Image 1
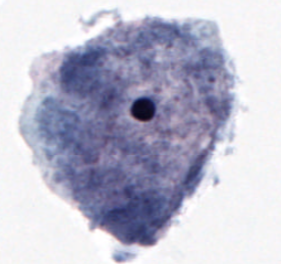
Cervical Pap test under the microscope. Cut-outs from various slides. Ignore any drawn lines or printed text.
Finding: Gardnerella vaginalis
Category: organism
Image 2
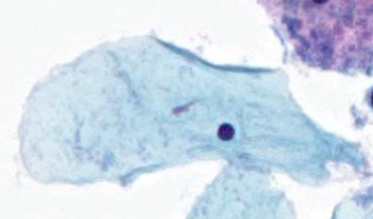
Finding: superficial squamous cell(s)
Category: normal cellular component
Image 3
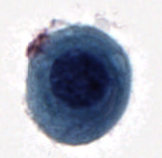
Finding: parabasal cell(s)
Category: normal cellular component
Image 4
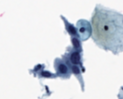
Finding: squamous metaplasia
Category: non-neoplastic finding
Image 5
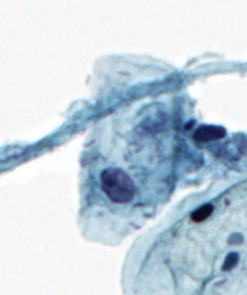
Finding: intermediate squamous cell(s)
Category: normal cellular component
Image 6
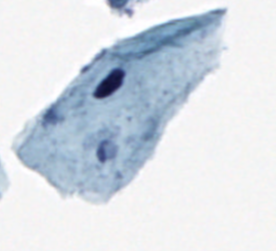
Finding: superficial squamous cell(s)
Category: normal cellular component
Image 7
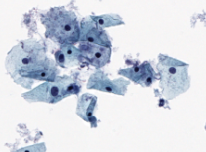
Finding: Gardnerella vaginalis
Category: organism
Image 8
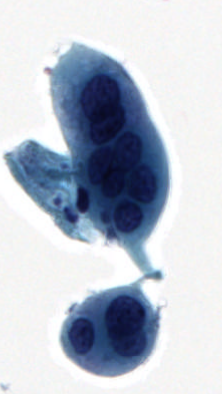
Finding: atypical squamous cells, cannot exclude HSIL (ASC-H)
Category: epithelial cell abnormality, squamous